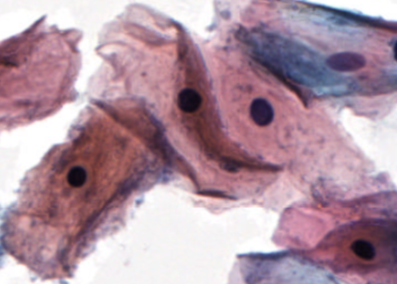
Cervical cytology, Papanicolaou stain.
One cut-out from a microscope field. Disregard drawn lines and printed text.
Seen here: superficial squamous cell(s) (category: normal cellular component).